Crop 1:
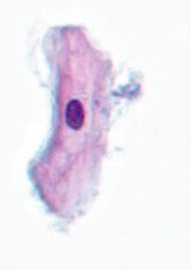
Cervical cytology, Papanicolaou stain.
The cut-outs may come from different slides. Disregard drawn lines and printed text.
This shows atypical squamous cells of undetermined significance (ASC-US).
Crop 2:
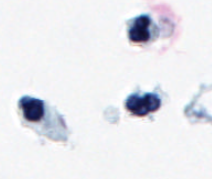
This shows neutrophil(s).
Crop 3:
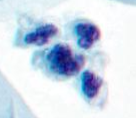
Interpretation: neutrophil(s).
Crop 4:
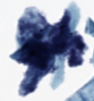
Shift in flora suggestive of bacterial vaginosis.
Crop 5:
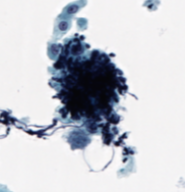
Read as intermediate squamous cell(s).